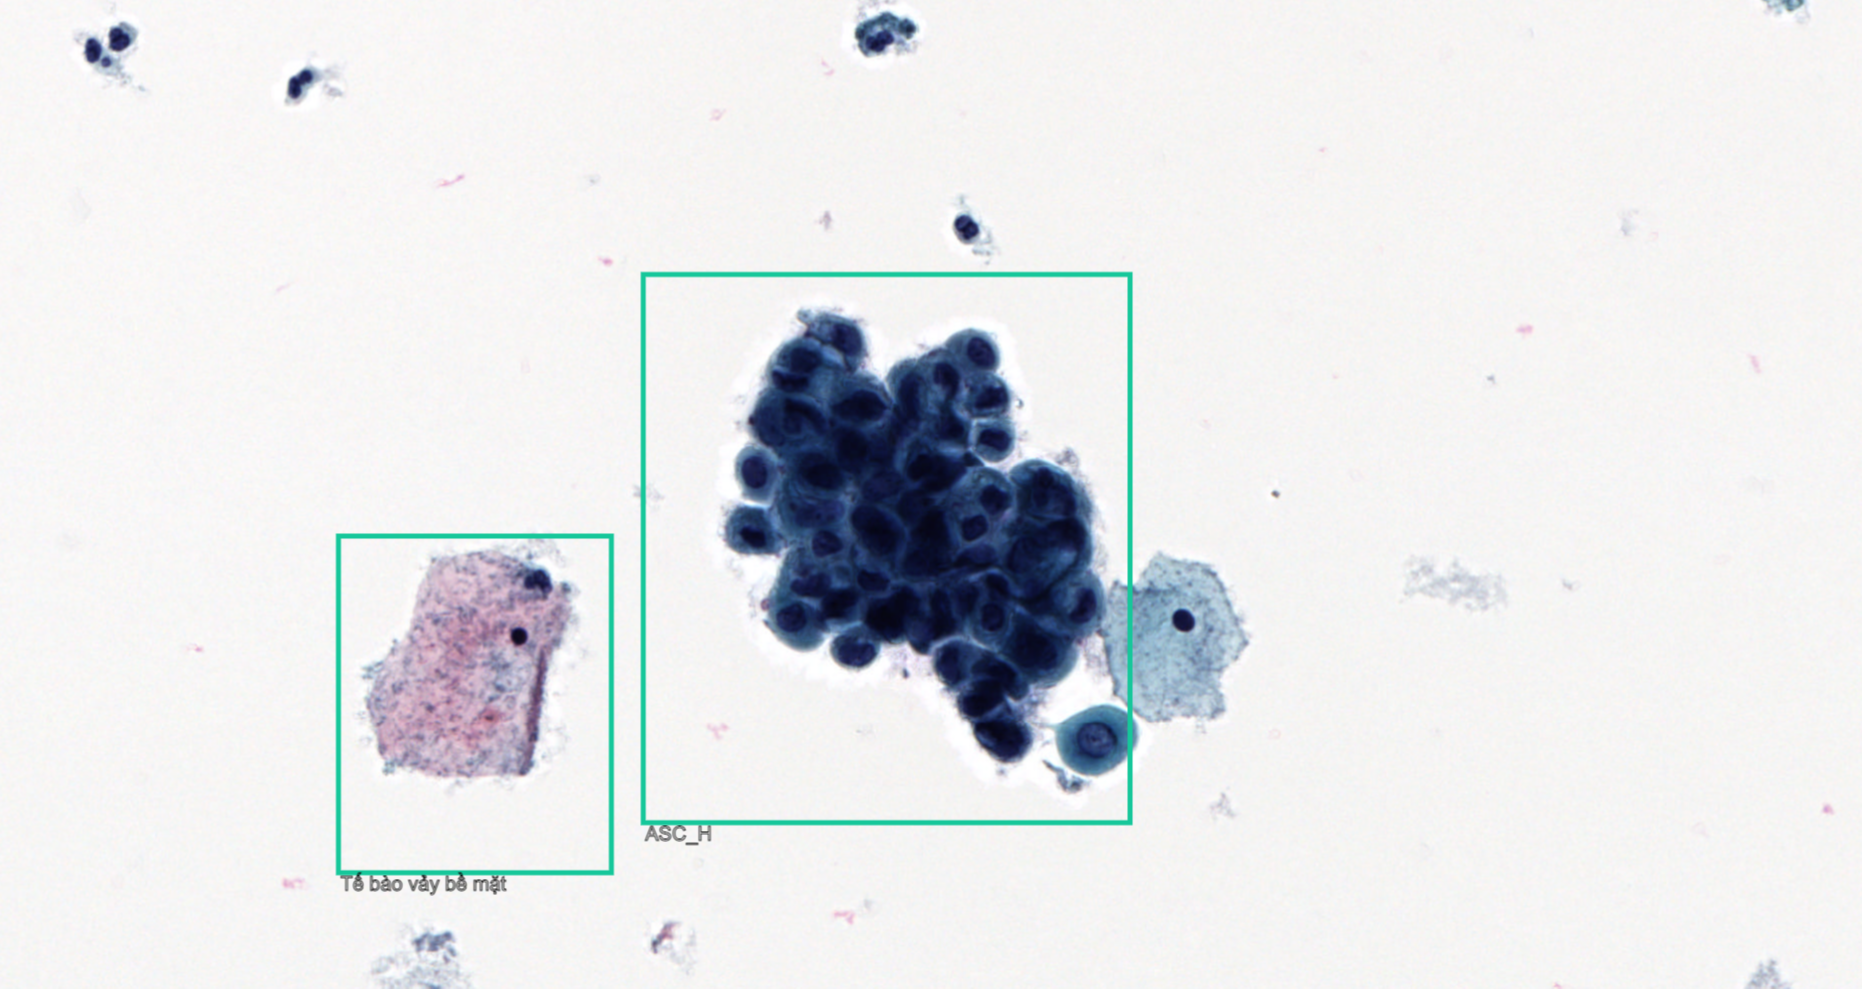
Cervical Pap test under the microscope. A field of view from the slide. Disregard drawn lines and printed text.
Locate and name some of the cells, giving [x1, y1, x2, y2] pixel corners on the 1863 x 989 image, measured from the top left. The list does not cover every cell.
Superficial squamous cell(s) at [303, 496, 684, 834]
Superficial squamous cell(s) at [339, 537, 612, 873]